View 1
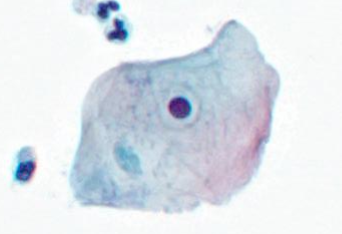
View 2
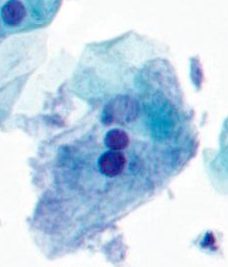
Cervical Pap test under the microscope.
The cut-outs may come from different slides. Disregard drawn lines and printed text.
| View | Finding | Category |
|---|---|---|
| 1 | superficial squamous cell(s) | normal cellular component |
| 2 | Gardnerella vaginalis (shift in flora suggestive of bacterial vaginosis) | organism |